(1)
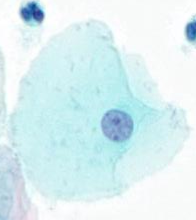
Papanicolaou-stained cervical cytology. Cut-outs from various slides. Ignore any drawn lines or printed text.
The finding here is intermediate squamous cell(s).
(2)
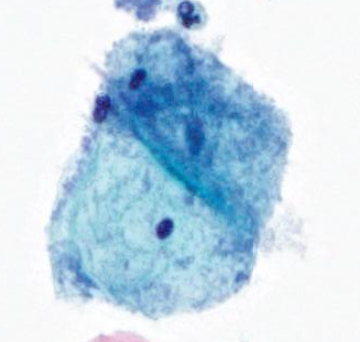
Superficial squamous cell(s). Category: normal cellular component.
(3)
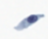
Endocervical glandular cell(s). Category: normal cellular component.
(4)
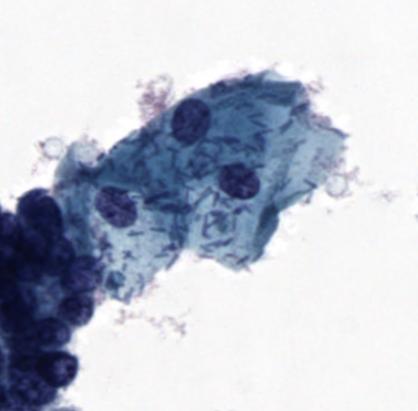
Interpretation: intermediate squamous cell(s).